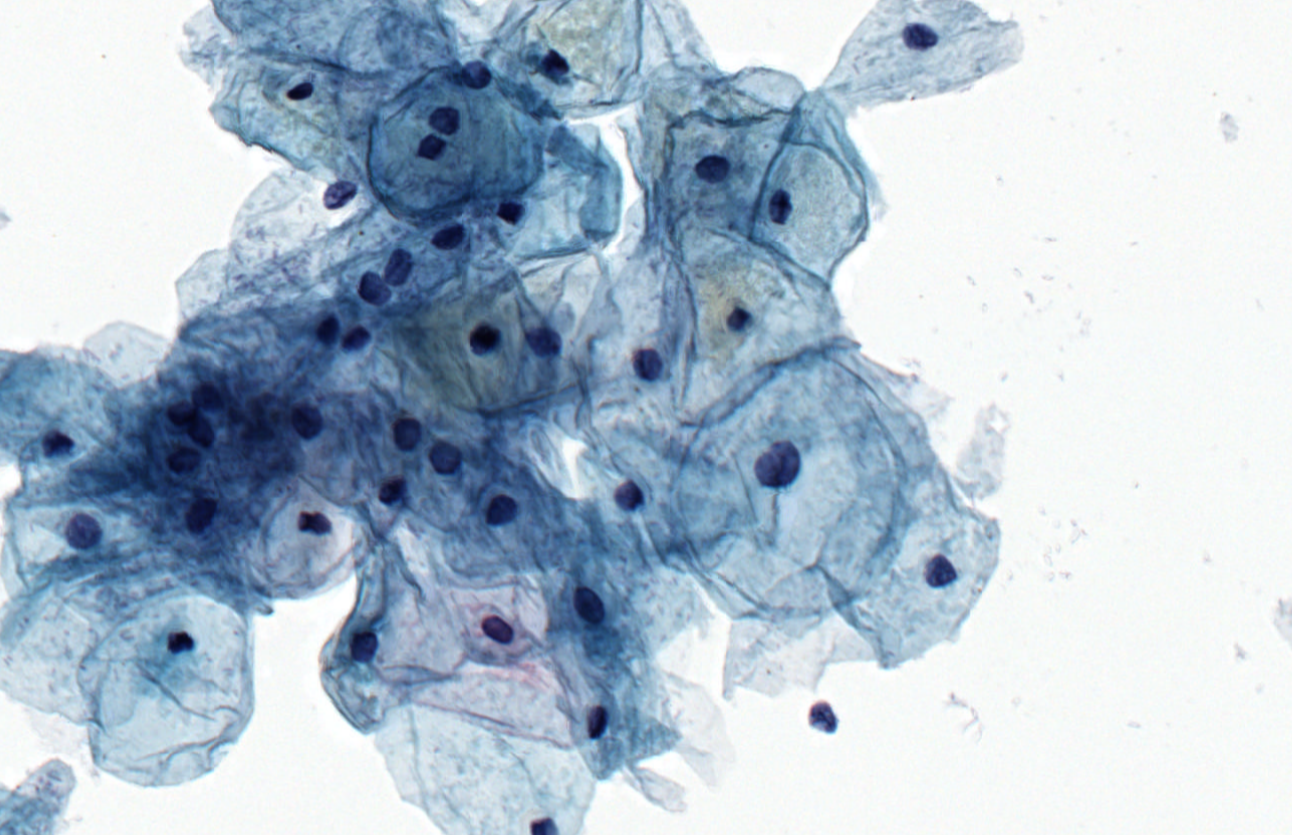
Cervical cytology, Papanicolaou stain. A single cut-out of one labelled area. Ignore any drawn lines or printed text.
Gardnerella vaginalis (shift in flora suggestive of bacterial vaginosis).